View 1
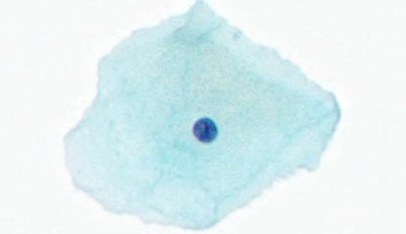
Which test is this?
Cervical cytology, Papanicolaou stain.
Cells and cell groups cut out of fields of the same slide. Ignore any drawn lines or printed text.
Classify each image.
This shows intermediate squamous cell(s).
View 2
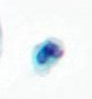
Read as polymorphonuclear neutrophil(s).
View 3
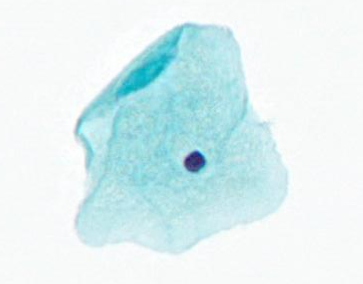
Superficial squamous cell(s). Category: normal cellular component.
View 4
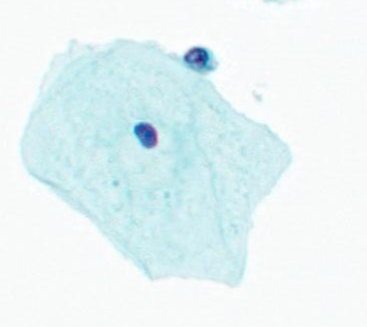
Read as intermediate squamous cell(s).
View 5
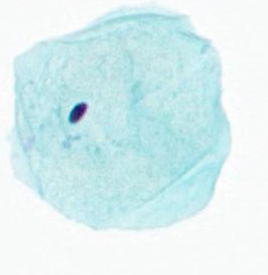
Read as superficial squamous cell(s).
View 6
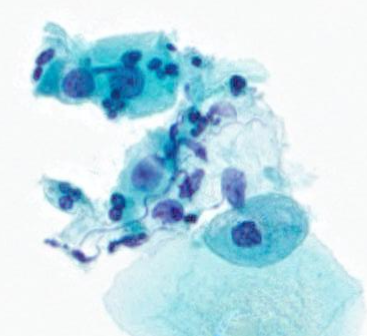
Read as squamous metaplasia.
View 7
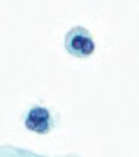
Interpretation: polymorphonuclear neutrophil(s).
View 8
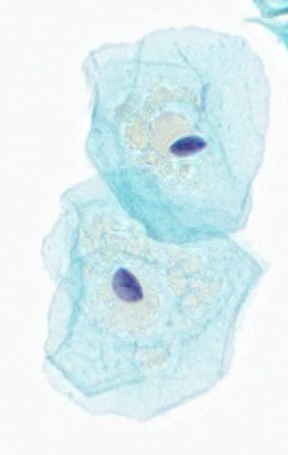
Intermediate squamous cell(s). Category: normal cellular component.